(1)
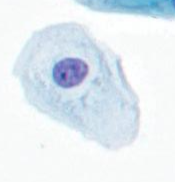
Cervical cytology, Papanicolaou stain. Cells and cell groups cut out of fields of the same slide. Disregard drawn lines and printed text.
Finding: intermediate squamous cell(s)
Category: normal cellular component
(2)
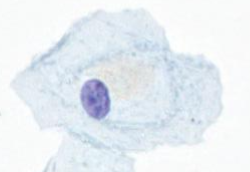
Finding: intermediate squamous cell(s)
Category: normal cellular component
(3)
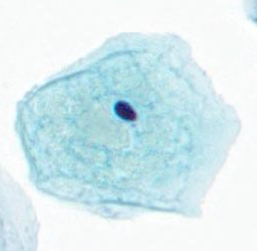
Finding: superficial squamous cell(s)
Category: normal cellular component
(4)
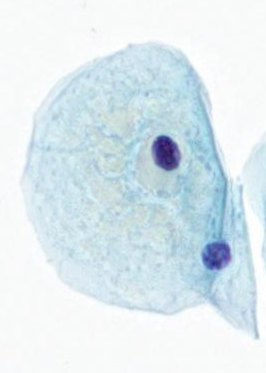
Finding: superficial squamous cell(s)
Category: normal cellular component